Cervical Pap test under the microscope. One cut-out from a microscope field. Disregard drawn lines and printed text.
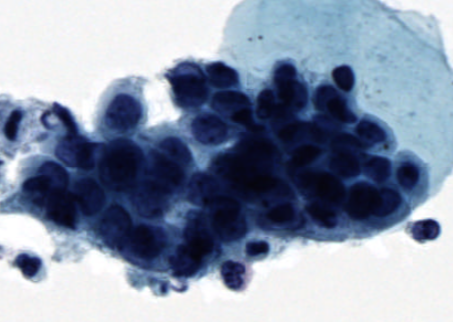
This shows endocervical glandular cell(s).